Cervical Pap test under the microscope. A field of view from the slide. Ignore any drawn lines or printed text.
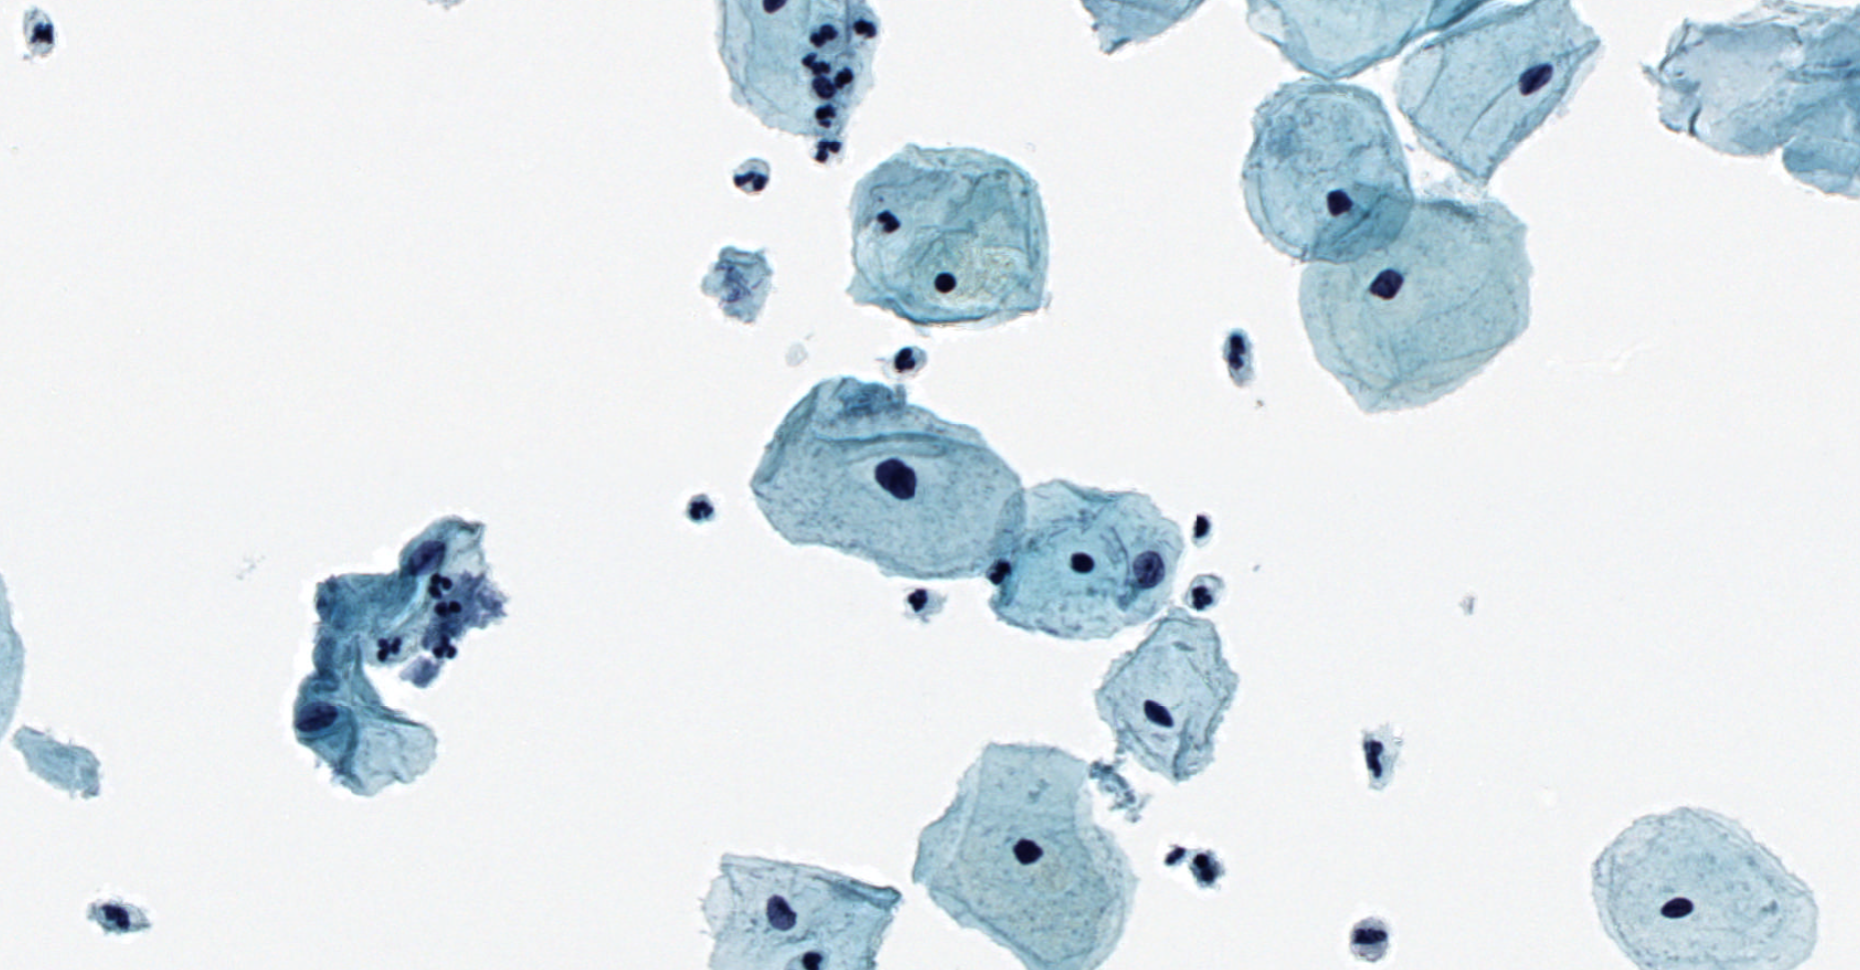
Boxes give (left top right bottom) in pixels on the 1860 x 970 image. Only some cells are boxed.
- (684 815 907 969): intermediate squamous cell(s)
- (730 376 1251 668): intermediate squamous cell(s)
- (804 136 1082 340): intermediate squamous cell(s)
- (884 711 1180 961): intermediate squamous cell(s)
- (1228 70 1557 425): intermediate squamous cell(s)
- (1577 765 1838 970): intermediate squamous cell(s)